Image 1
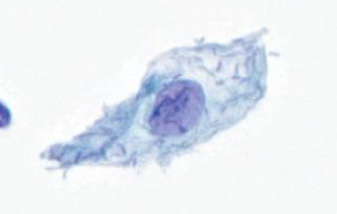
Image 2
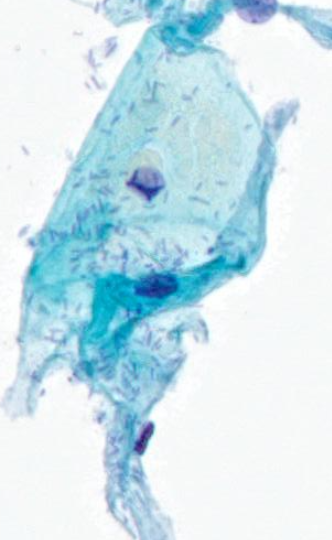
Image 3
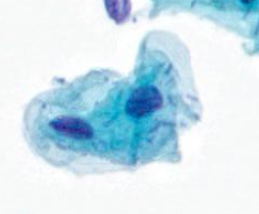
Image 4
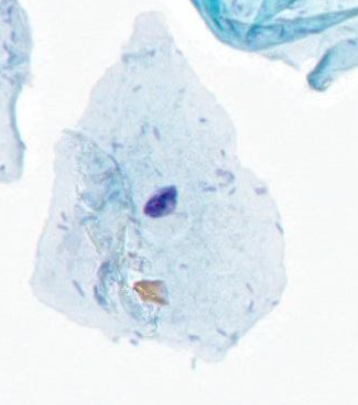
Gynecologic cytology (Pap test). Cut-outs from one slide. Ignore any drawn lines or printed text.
Image 1: ASC-US
Image 2: intermediate squamous cell(s)
Image 3: ASC-US
Image 4: intermediate squamous cell(s)